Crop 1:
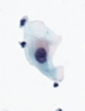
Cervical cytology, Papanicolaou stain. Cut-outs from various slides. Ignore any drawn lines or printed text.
Interpretation: LSIL.
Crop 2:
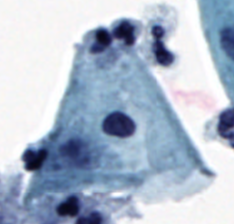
This shows intermediate squamous cell(s).